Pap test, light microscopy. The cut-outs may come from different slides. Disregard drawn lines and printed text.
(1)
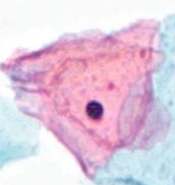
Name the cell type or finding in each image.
Superficial squamous cell(s). Category: normal cellular component.
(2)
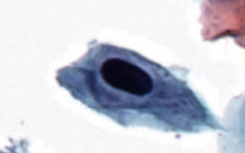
Interpretation: low-grade squamous intraepithelial lesion (LSIL).
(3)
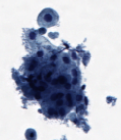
Parabasal cell(s). Category: normal cellular component.
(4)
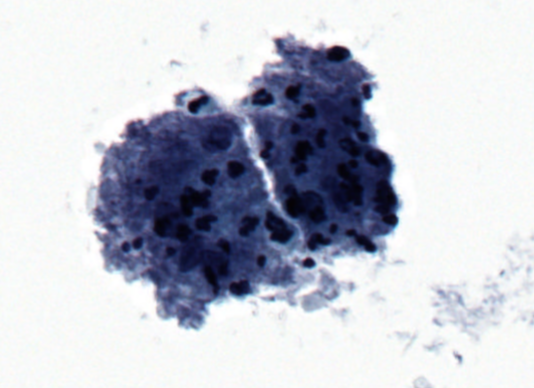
Polymorphonuclear neutrophil(s).